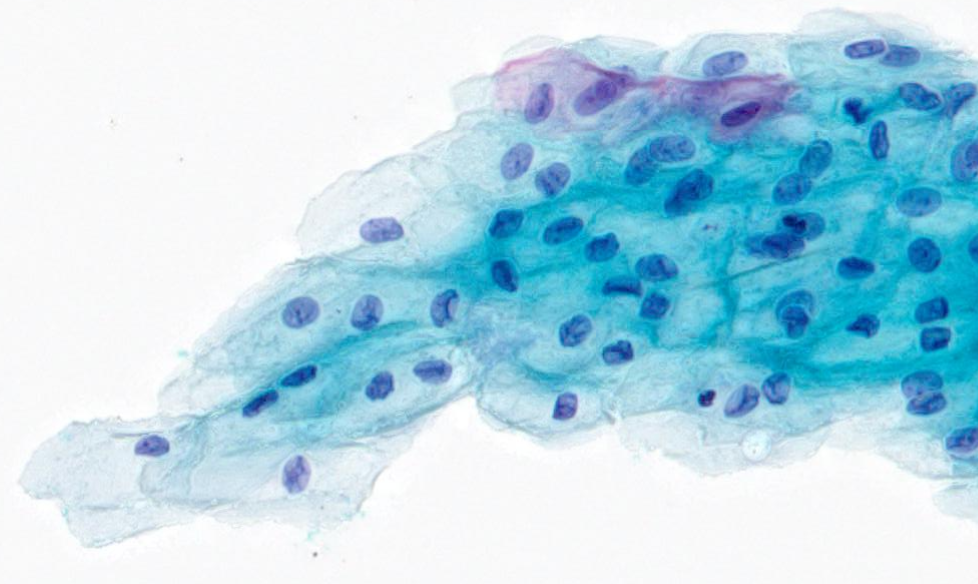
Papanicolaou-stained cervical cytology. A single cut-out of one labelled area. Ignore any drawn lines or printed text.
The finding here is intermediate squamous cell(s).